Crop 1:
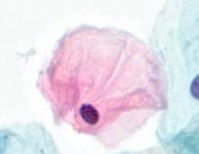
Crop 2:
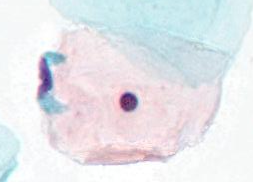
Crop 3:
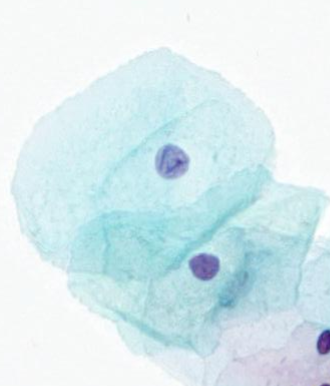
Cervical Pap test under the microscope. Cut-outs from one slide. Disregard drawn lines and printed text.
Crop 1: superficial squamous cell(s)
Crop 2: superficial squamous cell(s)
Crop 3: intermediate squamous cell(s)